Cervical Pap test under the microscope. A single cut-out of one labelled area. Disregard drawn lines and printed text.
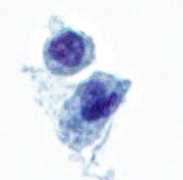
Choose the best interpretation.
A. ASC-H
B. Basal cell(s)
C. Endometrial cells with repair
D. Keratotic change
A. ASC-H